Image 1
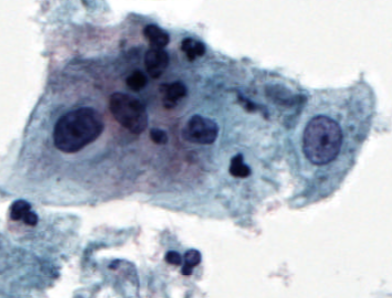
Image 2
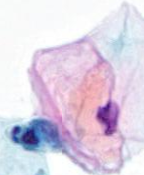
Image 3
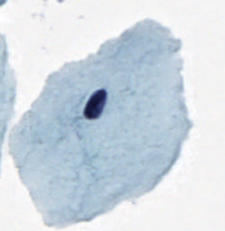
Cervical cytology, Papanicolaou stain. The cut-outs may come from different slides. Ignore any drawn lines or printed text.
{"image_1": "squamous cell(s) with repair", "image_2": "superficial squamous cell(s)", "image_3": "intermediate squamous cell(s)"}